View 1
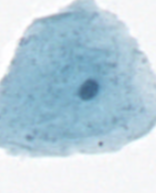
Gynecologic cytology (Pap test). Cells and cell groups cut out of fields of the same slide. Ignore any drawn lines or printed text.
{"finding": "superficial squamous cell(s)", "category": "normal cellular component"}
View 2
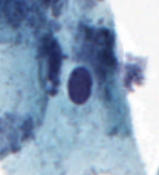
{"finding": "intermediate squamous cell(s)", "category": "normal cellular component"}
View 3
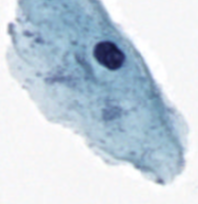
{"finding": "superficial squamous cell(s)", "category": "normal cellular component"}